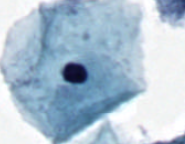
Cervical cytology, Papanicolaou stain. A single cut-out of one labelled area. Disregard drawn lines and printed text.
Finding: superficial squamous cell(s)
Category: normal cellular component